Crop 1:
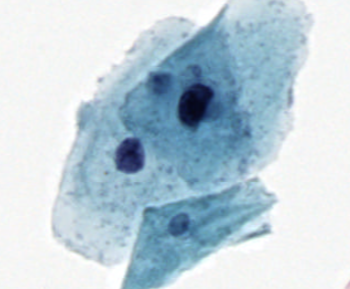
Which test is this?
Cervical Pap test under the microscope.
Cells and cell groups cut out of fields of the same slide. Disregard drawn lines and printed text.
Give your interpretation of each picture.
Seen here: intermediate squamous cell(s) (category: normal cellular component).
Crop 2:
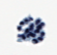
This shows neutrophil(s).
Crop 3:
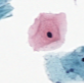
Seen here: superficial squamous cell(s) (category: normal cellular component).